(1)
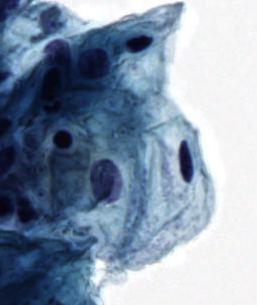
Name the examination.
Cervical Pap test under the microscope.
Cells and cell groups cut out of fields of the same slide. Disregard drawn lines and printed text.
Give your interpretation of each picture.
Interpretation: intermediate squamous cell(s).
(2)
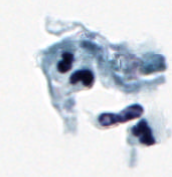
The finding here is polymorphonuclear neutrophil(s).
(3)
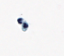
Read as polymorphonuclear neutrophil(s).
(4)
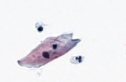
Read as keratotic change.